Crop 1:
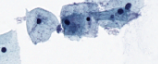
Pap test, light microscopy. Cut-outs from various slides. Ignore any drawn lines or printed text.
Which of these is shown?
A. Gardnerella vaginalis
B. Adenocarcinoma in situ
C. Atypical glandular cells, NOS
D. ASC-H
A. Gardnerella vaginalis
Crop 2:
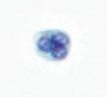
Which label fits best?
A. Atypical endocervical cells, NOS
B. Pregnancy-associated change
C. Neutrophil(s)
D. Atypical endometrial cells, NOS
C. Neutrophil(s)